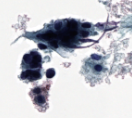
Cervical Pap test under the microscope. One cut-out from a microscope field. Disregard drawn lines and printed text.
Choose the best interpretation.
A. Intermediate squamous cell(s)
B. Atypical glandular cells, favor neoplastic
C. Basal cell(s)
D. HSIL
D. HSIL